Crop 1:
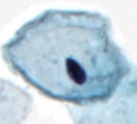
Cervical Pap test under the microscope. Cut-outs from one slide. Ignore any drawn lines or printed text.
Finding: intermediate squamous cell(s)
Category: normal cellular component
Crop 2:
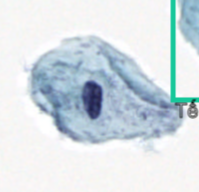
Finding: intermediate squamous cell(s)
Category: normal cellular component
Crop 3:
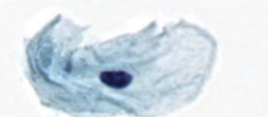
Finding: intermediate squamous cell(s)
Category: normal cellular component
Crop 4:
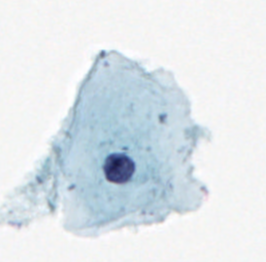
Finding: intermediate squamous cell(s)
Category: normal cellular component
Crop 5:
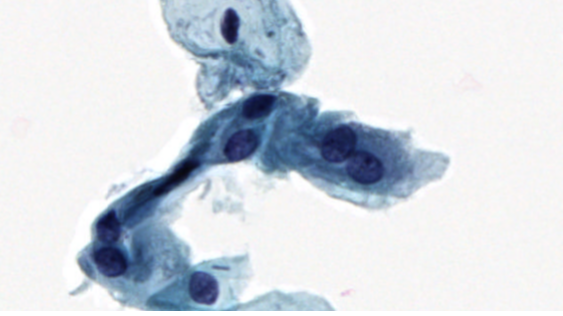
Finding: squamous metaplasia
Category: non-neoplastic finding